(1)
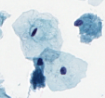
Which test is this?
Cervical Pap test under the microscope.
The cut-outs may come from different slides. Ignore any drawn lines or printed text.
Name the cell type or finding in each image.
Read as intermediate squamous cell(s).
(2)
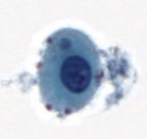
Parabasal cell(s). Category: normal cellular component.
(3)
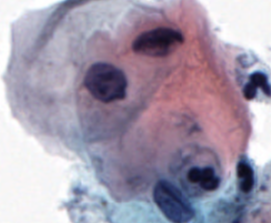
Superficial squamous cell(s).
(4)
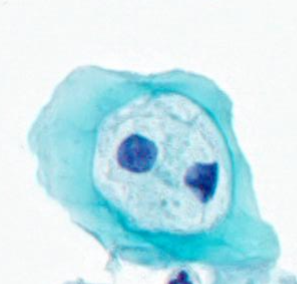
LSIL. Category: epithelial cell abnormality, squamous.
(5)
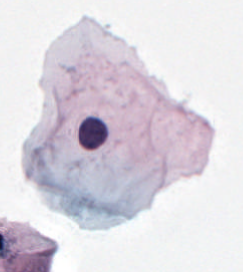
This shows superficial squamous cell(s).
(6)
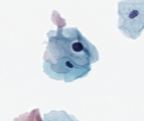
Seen here: intermediate squamous cell(s) (category: normal cellular component).
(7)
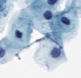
The finding here is Candida spp.
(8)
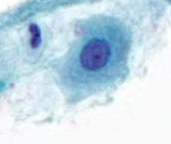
Read as squamous metaplasia.